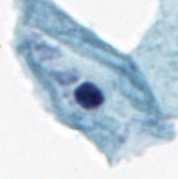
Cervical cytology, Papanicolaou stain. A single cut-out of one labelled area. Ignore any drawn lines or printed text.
Finding: superficial squamous cell(s)
Category: normal cellular component